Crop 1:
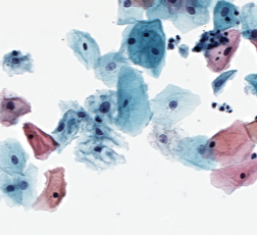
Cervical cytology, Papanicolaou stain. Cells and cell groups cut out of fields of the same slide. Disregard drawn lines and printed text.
Finding: intermediate squamous cell(s)
Category: normal cellular component
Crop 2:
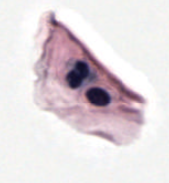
Finding: superficial squamous cell(s)
Category: normal cellular component